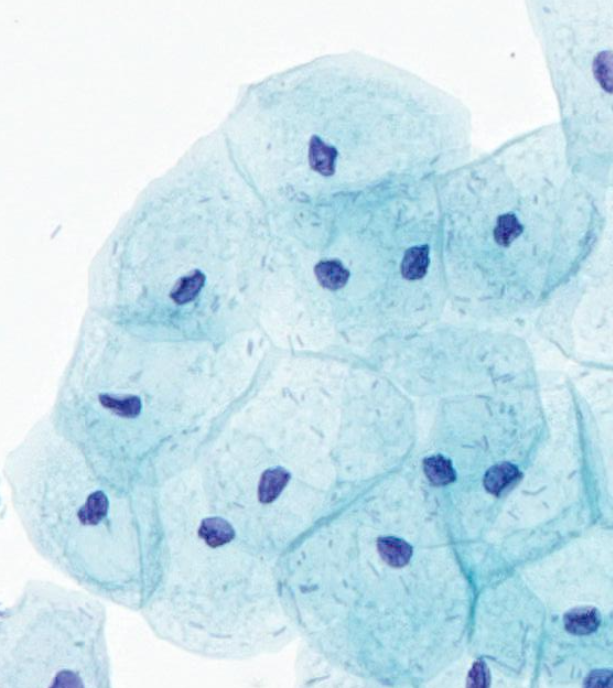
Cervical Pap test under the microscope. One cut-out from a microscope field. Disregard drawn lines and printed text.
{"finding": "superficial squamous cell(s)", "category": "normal cellular component"}